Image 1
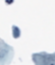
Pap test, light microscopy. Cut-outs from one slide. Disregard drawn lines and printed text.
Finding: Trichomonas vaginalis
Category: organism
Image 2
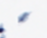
Finding: Trichomonas vaginalis
Category: organism
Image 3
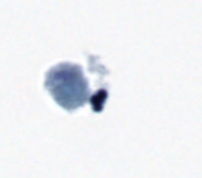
Finding: Trichomonas vaginalis
Category: organism
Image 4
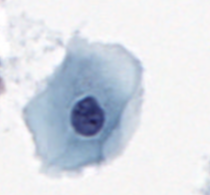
Finding: intermediate squamous cell(s)
Category: normal cellular component
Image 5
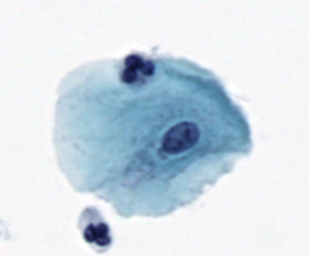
Finding: intermediate squamous cell(s)
Category: normal cellular component
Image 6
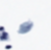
Finding: Trichomonas vaginalis
Category: organism